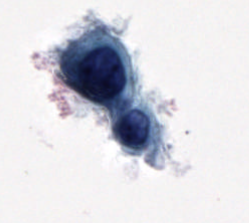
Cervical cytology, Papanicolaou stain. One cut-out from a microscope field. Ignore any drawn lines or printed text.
This shows HSIL.